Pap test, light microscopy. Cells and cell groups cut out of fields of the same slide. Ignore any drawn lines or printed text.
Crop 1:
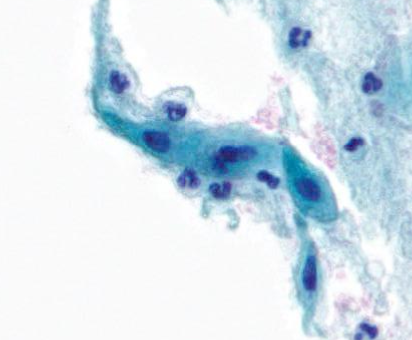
Squamous metaplasia.
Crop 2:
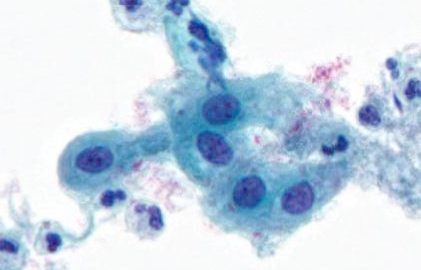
Interpretation: squamous metaplasia.
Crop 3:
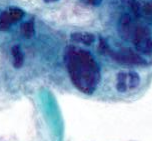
Squamous cell carcinoma (SCC). Category: epithelial cell abnormality, squamous.
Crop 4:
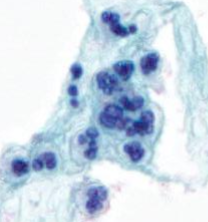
The finding here is polymorphonuclear neutrophil(s).
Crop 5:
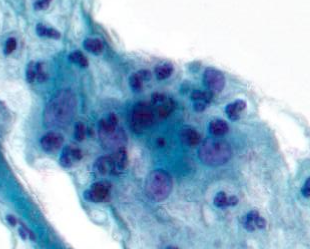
Seen here: squamous cell(s) with repair (category: non-neoplastic finding).
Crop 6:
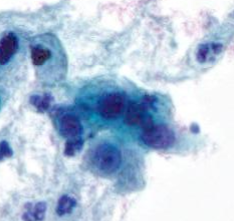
This shows ASC-H.